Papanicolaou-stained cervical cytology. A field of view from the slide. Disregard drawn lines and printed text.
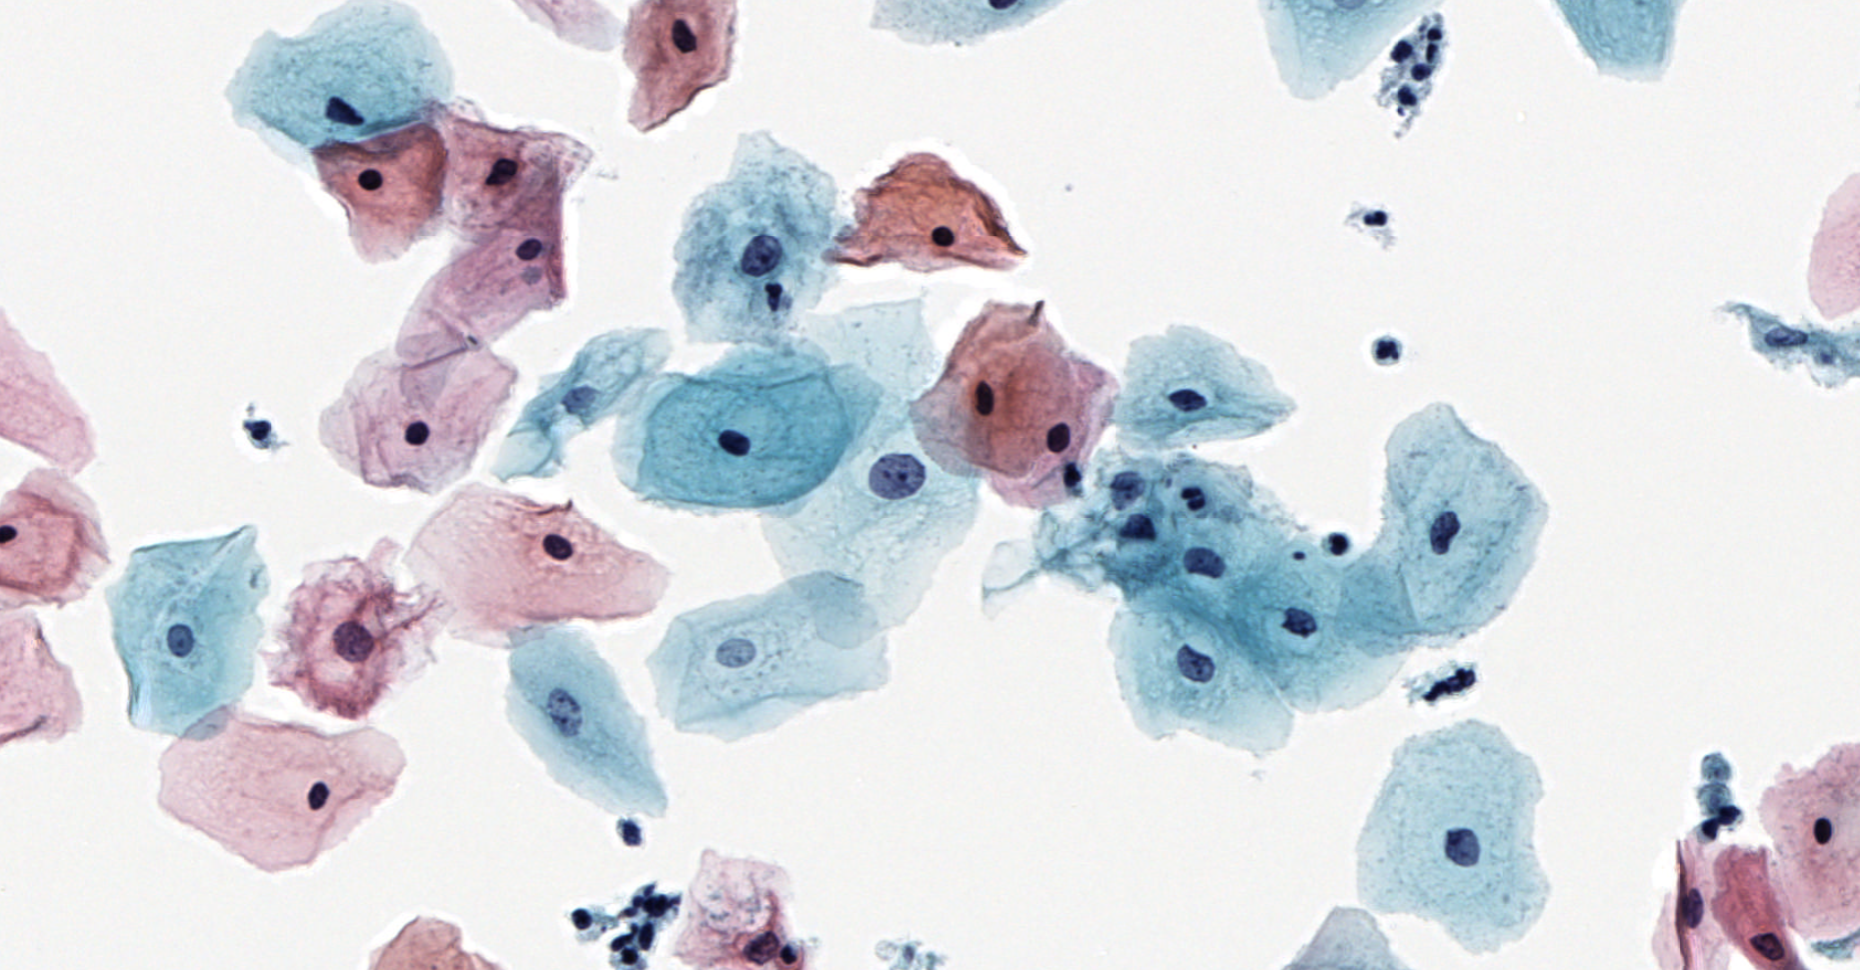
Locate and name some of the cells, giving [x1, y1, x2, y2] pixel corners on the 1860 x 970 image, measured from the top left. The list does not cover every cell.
Intermediate squamous cell(s) at [74, 506, 312, 764]
Superficial squamous cell(s) at [251, 25, 470, 258]
Superficial squamous cell(s) at [294, 269, 547, 511]
Intermediate squamous cell(s) at [418, 586, 704, 846]
Intermediate squamous cell(s) at [710, 341, 1057, 676]
Superficial squamous cell(s) at [792, 126, 1038, 316]
Intermediate squamous cell(s) at [1093, 568, 1285, 783]
Intermediate squamous cell(s) at [1296, 382, 1600, 674]
Intermediate squamous cell(s) at [1305, 697, 1606, 966]
Polymorphonuclear neutrophil(s) at [1319, 13, 1518, 178]